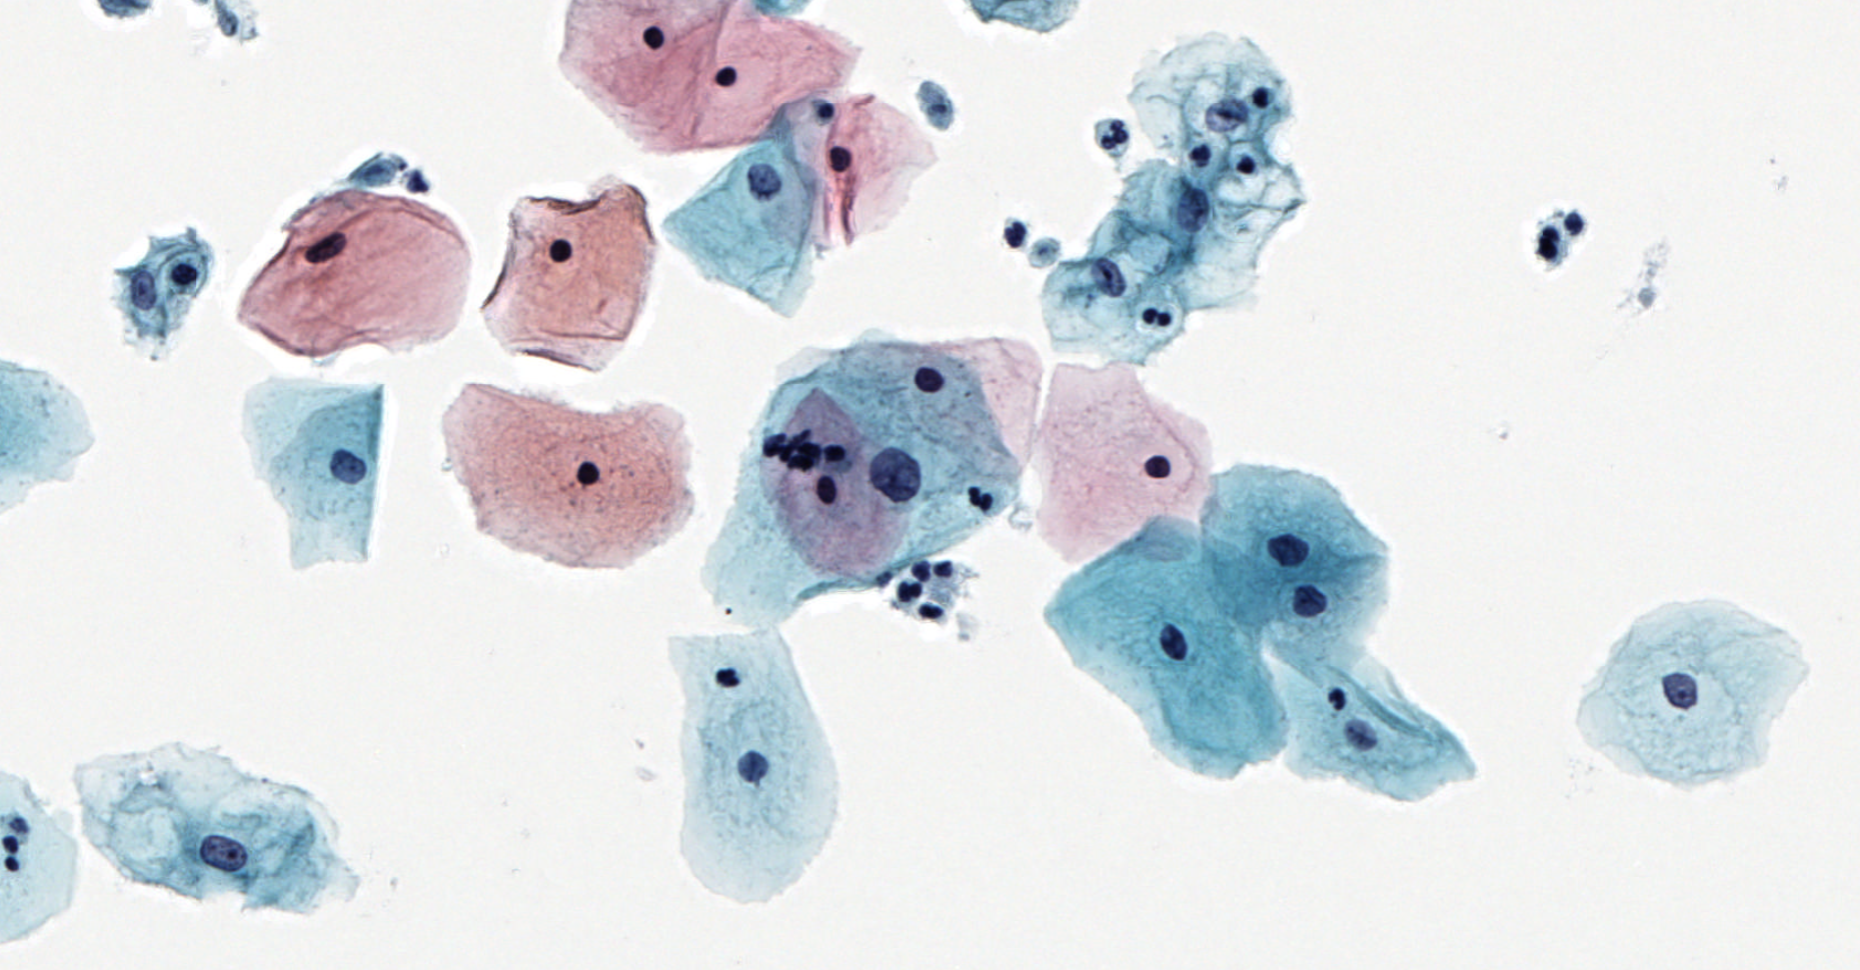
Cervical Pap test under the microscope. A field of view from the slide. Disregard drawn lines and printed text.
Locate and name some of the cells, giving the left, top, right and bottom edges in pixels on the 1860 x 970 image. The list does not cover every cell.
1. Intermediate squamous cell(s): left=63, top=728, right=362, bottom=970
2. Intermediate squamous cell(s): left=129, top=375, right=412, bottom=613
3. Superficial squamous cell(s): left=244, top=135, right=475, bottom=378
4. Superficial squamous cell(s): left=450, top=384, right=679, bottom=597
5. Superficial squamous cell(s): left=482, top=174, right=661, bottom=359
6. Intermediate squamous cell(s): left=570, top=622, right=934, bottom=898
7. Intermediate squamous cell(s): left=667, top=113, right=864, bottom=316
8. Squamous cell(s) with repair: left=747, top=332, right=1020, bottom=604
9. Squamous cell(s) with repair: left=1032, top=68, right=1344, bottom=366
10. Intermediate squamous cell(s): left=1199, top=466, right=1428, bottom=663
11. Polymorphonuclear neutrophil(s): left=1495, top=185, right=1624, bottom=294
12. Intermediate squamous cell(s): left=1572, top=583, right=1808, bottom=807